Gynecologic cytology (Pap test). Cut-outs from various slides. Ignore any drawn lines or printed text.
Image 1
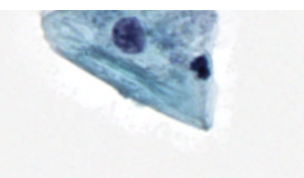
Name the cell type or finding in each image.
Intermediate squamous cell(s).
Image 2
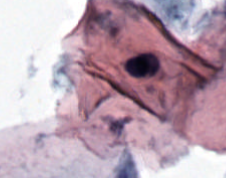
Interpretation: superficial squamous cell(s).
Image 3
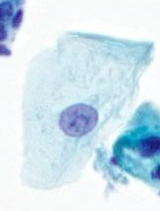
The finding here is intermediate squamous cell(s).
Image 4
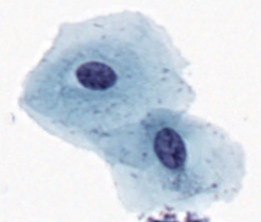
The finding here is endocervical cells with repair.
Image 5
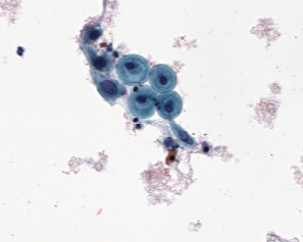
Read as HSIL.
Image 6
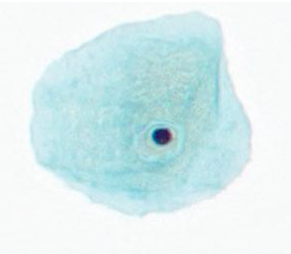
Seen here: superficial squamous cell(s) (category: normal cellular component).